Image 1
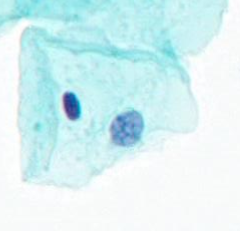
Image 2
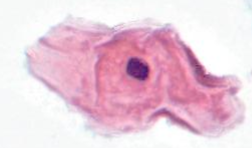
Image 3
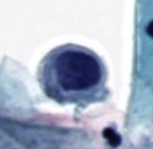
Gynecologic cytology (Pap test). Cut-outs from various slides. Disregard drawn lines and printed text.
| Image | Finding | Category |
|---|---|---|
| 1 | intermediate squamous cell(s) | normal cellular component |
| 2 | superficial squamous cell(s) | normal cellular component |
| 3 | atypical squamous cells, cannot exclude HSIL (ASC-H) | epithelial cell abnormality, squamous |